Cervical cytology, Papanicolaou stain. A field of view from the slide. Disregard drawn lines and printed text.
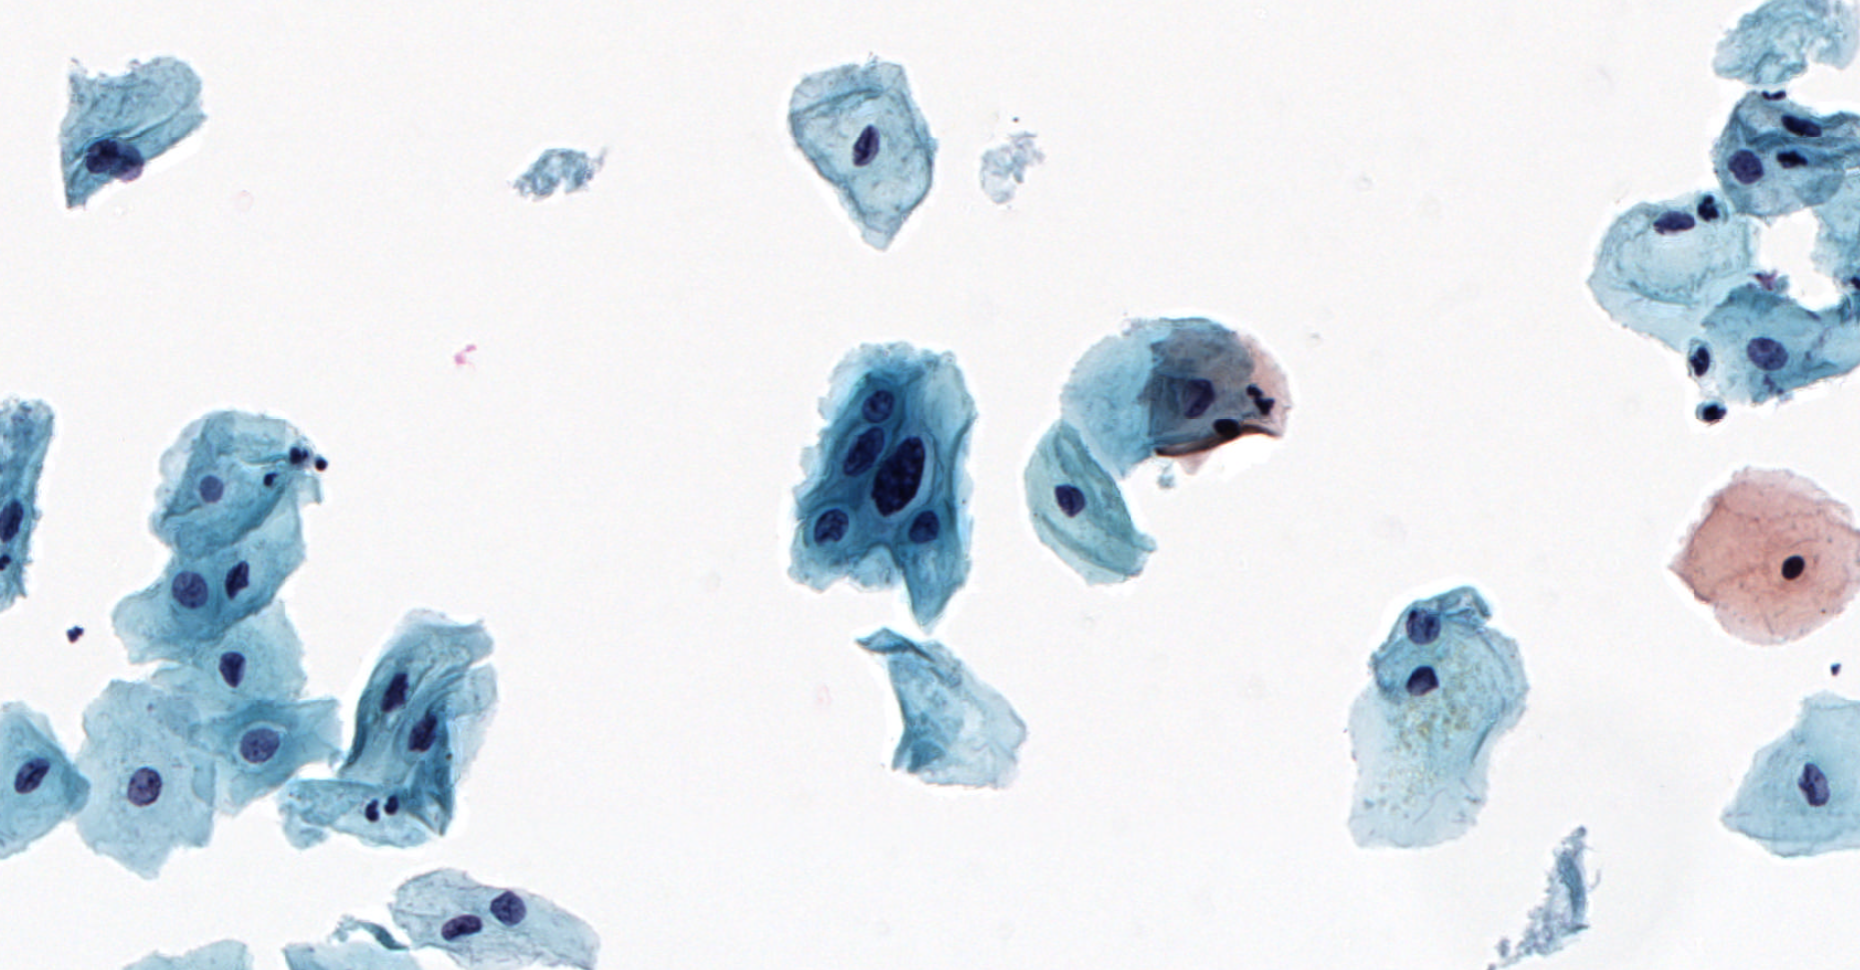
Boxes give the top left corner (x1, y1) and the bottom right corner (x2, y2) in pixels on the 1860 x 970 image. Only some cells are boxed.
1. Intermediate squamous cell(s): x1=0, y1=412, x2=409, y2=880
2. Intermediate squamous cell(s): x1=11, y1=21, x2=277, y2=257
3. ASC-H: x1=671, y1=309, x2=1108, y2=720
4. Intermediate squamous cell(s): x1=701, y1=0, x2=1075, y2=257
5. Intermediate squamous cell(s): x1=1246, y1=558, x2=1554, y2=866
6. Intermediate squamous cell(s): x1=1508, y1=80, x2=1860, y2=392
7. Superficial squamous cell(s): x1=1628, y1=453, x2=1860, y2=652
8. Intermediate squamous cell(s): x1=1700, y1=663, x2=1860, y2=932